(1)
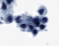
Cervical Pap test under the microscope.
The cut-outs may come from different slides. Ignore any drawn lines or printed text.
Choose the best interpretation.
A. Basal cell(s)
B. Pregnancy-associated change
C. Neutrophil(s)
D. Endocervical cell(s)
C. Neutrophil(s)
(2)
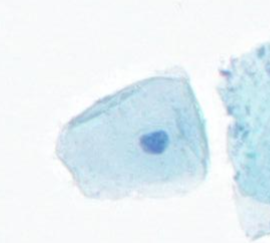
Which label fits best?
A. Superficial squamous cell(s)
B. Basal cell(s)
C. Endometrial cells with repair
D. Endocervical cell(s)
A. Superficial squamous cell(s)
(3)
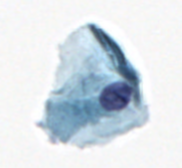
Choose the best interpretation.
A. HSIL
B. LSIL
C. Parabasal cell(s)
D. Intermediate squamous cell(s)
D. Intermediate squamous cell(s)